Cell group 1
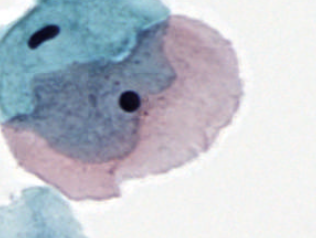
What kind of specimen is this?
Cervical Pap test under the microscope.
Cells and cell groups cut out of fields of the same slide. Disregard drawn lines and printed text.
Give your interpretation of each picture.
This shows superficial squamous cell(s).
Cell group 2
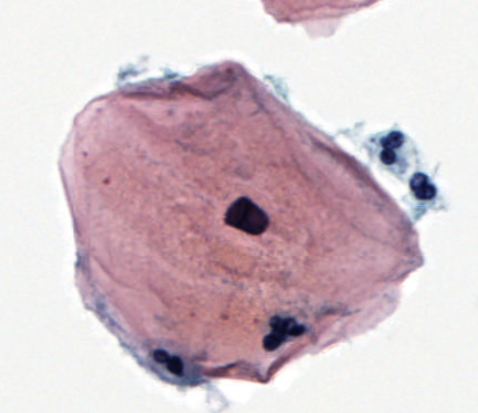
This shows superficial squamous cell(s).
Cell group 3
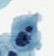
Interpretation: intermediate squamous cell(s).
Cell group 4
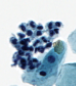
The finding here is neutrophil(s).